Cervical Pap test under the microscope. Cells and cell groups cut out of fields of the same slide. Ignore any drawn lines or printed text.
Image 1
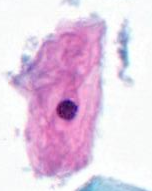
Superficial squamous cell(s). Category: normal cellular component.
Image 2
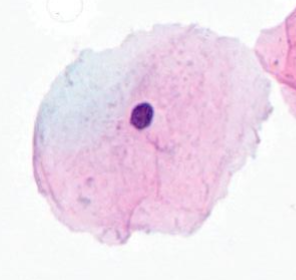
The finding here is superficial squamous cell(s).
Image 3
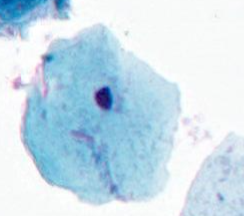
This shows superficial squamous cell(s).
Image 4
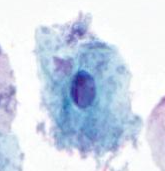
Read as Gardnerella vaginalis (shift in flora suggestive of bacterial vaginosis).
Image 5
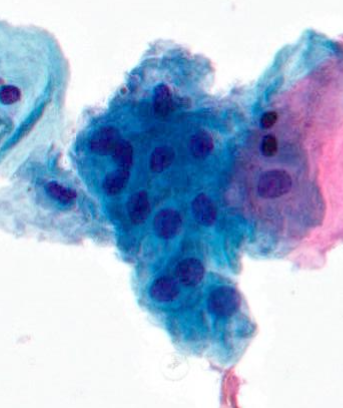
Seen here: squamous metaplasia (category: non-neoplastic finding).
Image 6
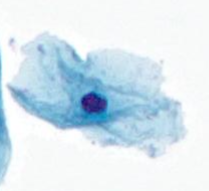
The finding here is superficial squamous cell(s).